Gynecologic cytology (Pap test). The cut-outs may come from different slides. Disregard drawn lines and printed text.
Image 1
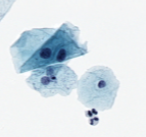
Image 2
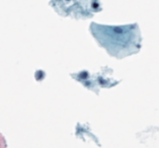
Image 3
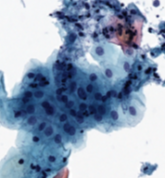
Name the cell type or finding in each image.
Image 1: intermediate squamous cell(s)
Image 2: Trichomonas vaginalis
Image 3: squamous cell(s) with repair